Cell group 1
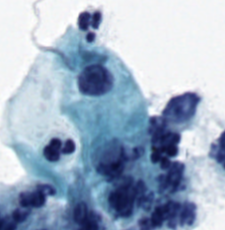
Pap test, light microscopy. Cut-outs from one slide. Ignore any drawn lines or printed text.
{"finding": "intermediate squamous cell(s)", "category": "normal cellular component"}
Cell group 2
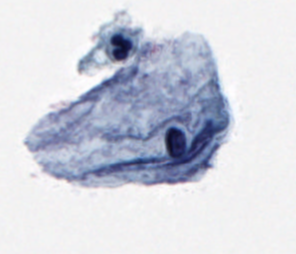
{"finding": "intermediate squamous cell(s)", "category": "normal cellular component"}
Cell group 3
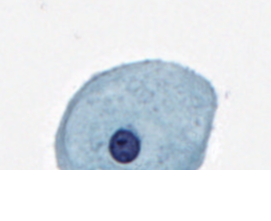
{"finding": "intermediate squamous cell(s)", "category": "normal cellular component"}
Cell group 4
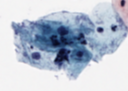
{"finding": "Gardnerella vaginalis", "category": "organism"}
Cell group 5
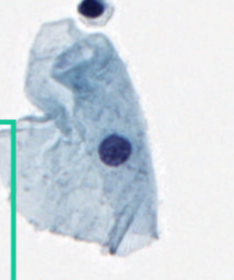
{"finding": "intermediate squamous cell(s)", "category": "normal cellular component"}